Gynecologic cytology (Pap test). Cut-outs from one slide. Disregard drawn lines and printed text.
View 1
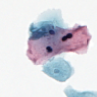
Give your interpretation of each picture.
Interpretation: superficial squamous cell(s).
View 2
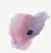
The finding here is superficial squamous cell(s).
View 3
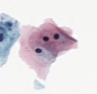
Read as superficial squamous cell(s).
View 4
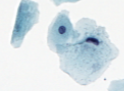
Superficial squamous cell(s).
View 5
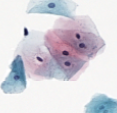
Superficial squamous cell(s). Category: normal cellular component.
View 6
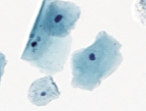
Seen here: superficial squamous cell(s) (category: normal cellular component).